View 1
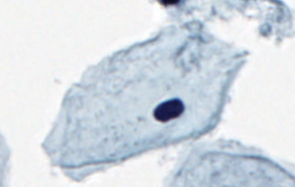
Papanicolaou-stained cervical cytology.
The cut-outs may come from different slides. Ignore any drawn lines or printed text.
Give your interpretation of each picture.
This shows superficial squamous cell(s).
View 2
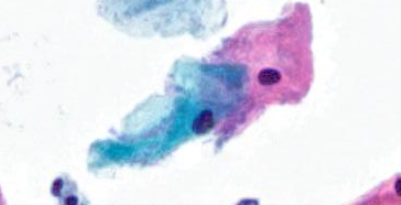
Superficial squamous cell(s). Category: normal cellular component.